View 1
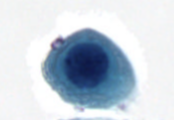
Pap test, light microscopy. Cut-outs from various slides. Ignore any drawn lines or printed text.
{"finding": "squamous metaplasia", "category": "non-neoplastic finding"}
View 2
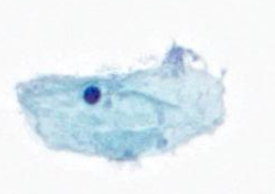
{"finding": "superficial squamous cell(s)", "category": "normal cellular component"}
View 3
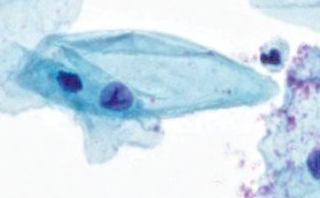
{"finding": "intermediate squamous cell(s)", "category": "normal cellular component"}